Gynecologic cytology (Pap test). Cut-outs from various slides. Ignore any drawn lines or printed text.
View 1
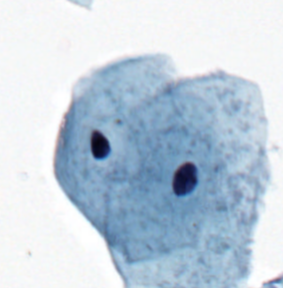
This shows intermediate squamous cell(s).
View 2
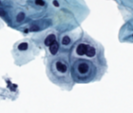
The finding here is low-grade squamous intraepithelial lesion (LSIL).
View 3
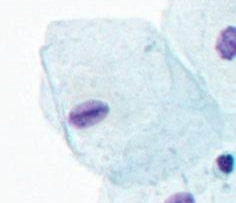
This shows intermediate squamous cell(s).
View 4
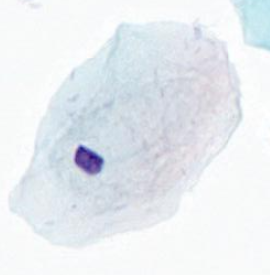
Interpretation: superficial squamous cell(s).
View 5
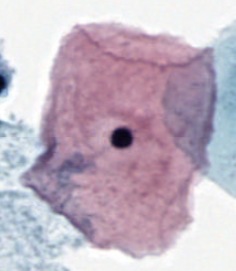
Superficial squamous cell(s). Category: normal cellular component.